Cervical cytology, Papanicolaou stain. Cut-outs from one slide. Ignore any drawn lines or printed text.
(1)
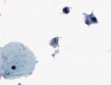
Read as Trichomonas vaginalis.
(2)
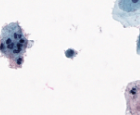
Read as Trichomonas vaginalis.
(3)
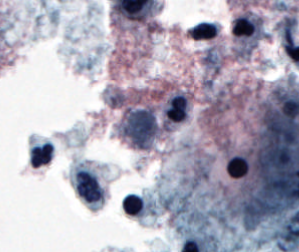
Trichomonas vaginalis. Category: organism.
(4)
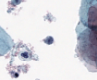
Read as Trichomonas vaginalis.
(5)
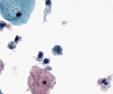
Seen here: Trichomonas vaginalis (category: organism).